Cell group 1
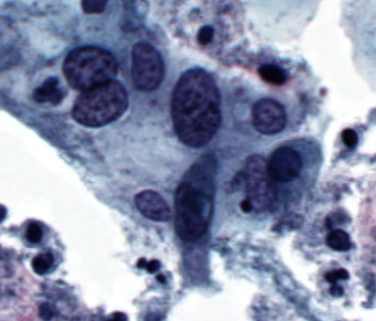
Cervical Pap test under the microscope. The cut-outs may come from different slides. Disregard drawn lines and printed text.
Read as HSIL.
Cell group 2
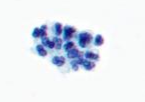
Interpretation: neutrophil(s).
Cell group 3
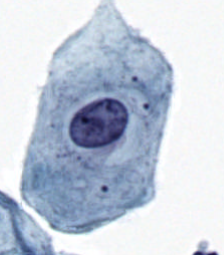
This shows low-grade squamous intraepithelial lesion (LSIL).
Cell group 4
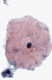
This shows superficial squamous cell(s).
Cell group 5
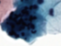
Neutrophil(s).
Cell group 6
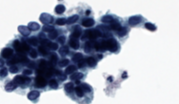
Interpretation: endometrial cells.
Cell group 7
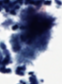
Interpretation: Actinomyces spp.
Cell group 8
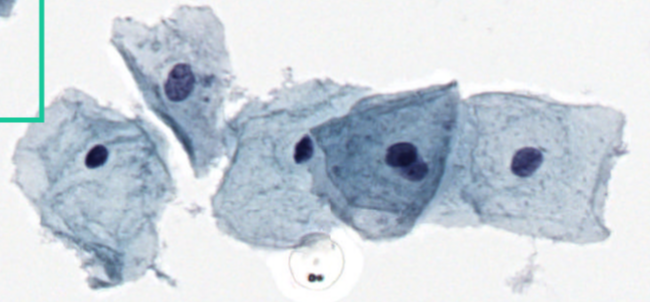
Interpretation: intermediate squamous cell(s).